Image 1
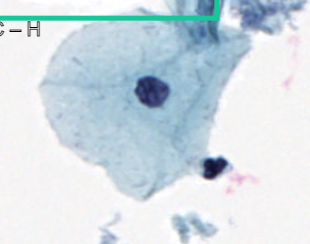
Cervical cytology, Papanicolaou stain.
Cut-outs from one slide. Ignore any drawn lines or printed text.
This shows intermediate squamous cell(s).
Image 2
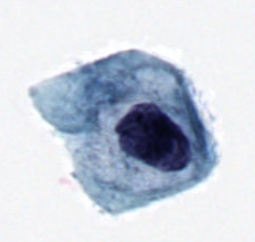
ASC-H. Category: epithelial cell abnormality, squamous.
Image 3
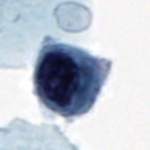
Seen here: ASC-H (category: epithelial cell abnormality, squamous).
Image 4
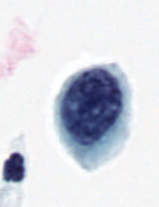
Read as ASC-H.
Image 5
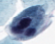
Seen here: low-grade squamous intraepithelial lesion (LSIL) (category: epithelial cell abnormality, squamous).
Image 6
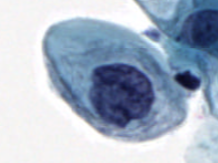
ASC-H.
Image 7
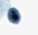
Interpretation: squamous metaplasia.
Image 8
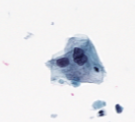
Low-grade squamous intraepithelial lesion (LSIL). Category: epithelial cell abnormality, squamous.